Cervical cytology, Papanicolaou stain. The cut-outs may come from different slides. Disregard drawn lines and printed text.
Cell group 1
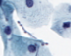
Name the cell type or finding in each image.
This shows Candida spp.
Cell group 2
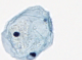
Read as superficial squamous cell(s).
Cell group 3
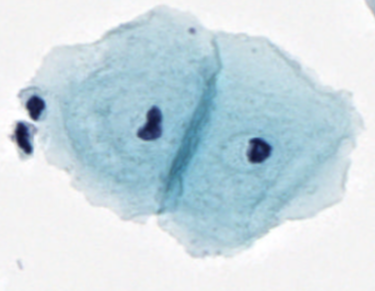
Interpretation: superficial squamous cell(s).
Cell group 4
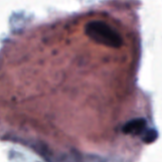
This shows superficial squamous cell(s).
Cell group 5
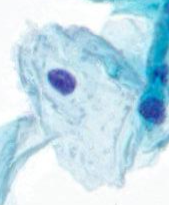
This shows intermediate squamous cell(s).
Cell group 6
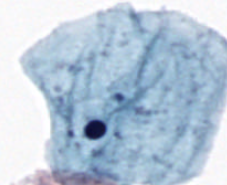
Seen here: superficial squamous cell(s) (category: normal cellular component).